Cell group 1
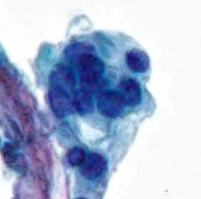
Pap test, light microscopy.
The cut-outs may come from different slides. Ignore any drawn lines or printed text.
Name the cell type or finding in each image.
This shows endocervical cell(s).
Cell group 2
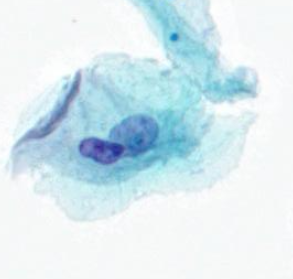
Read as LSIL.
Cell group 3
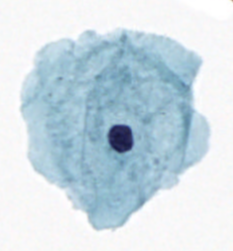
This shows intermediate squamous cell(s).